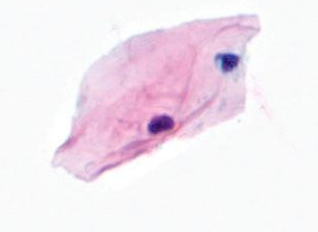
Gynecologic cytology (Pap test).
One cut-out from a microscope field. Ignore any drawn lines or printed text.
Seen here: superficial squamous cell(s) (category: normal cellular component).